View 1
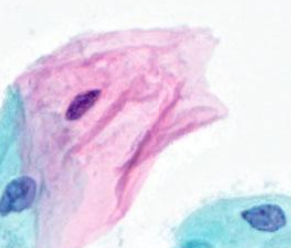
Pap test, light microscopy.
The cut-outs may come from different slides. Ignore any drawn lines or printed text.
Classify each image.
This shows LSIL.
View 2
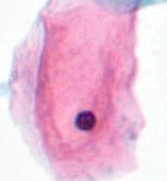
The finding here is superficial squamous cell(s).
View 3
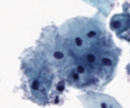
Interpretation: shift in flora suggestive of bacterial vaginosis.
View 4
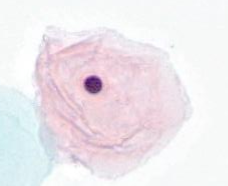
Seen here: superficial squamous cell(s) (category: normal cellular component).
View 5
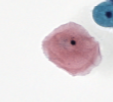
Superficial squamous cell(s).
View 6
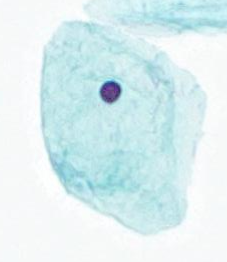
This shows superficial squamous cell(s).